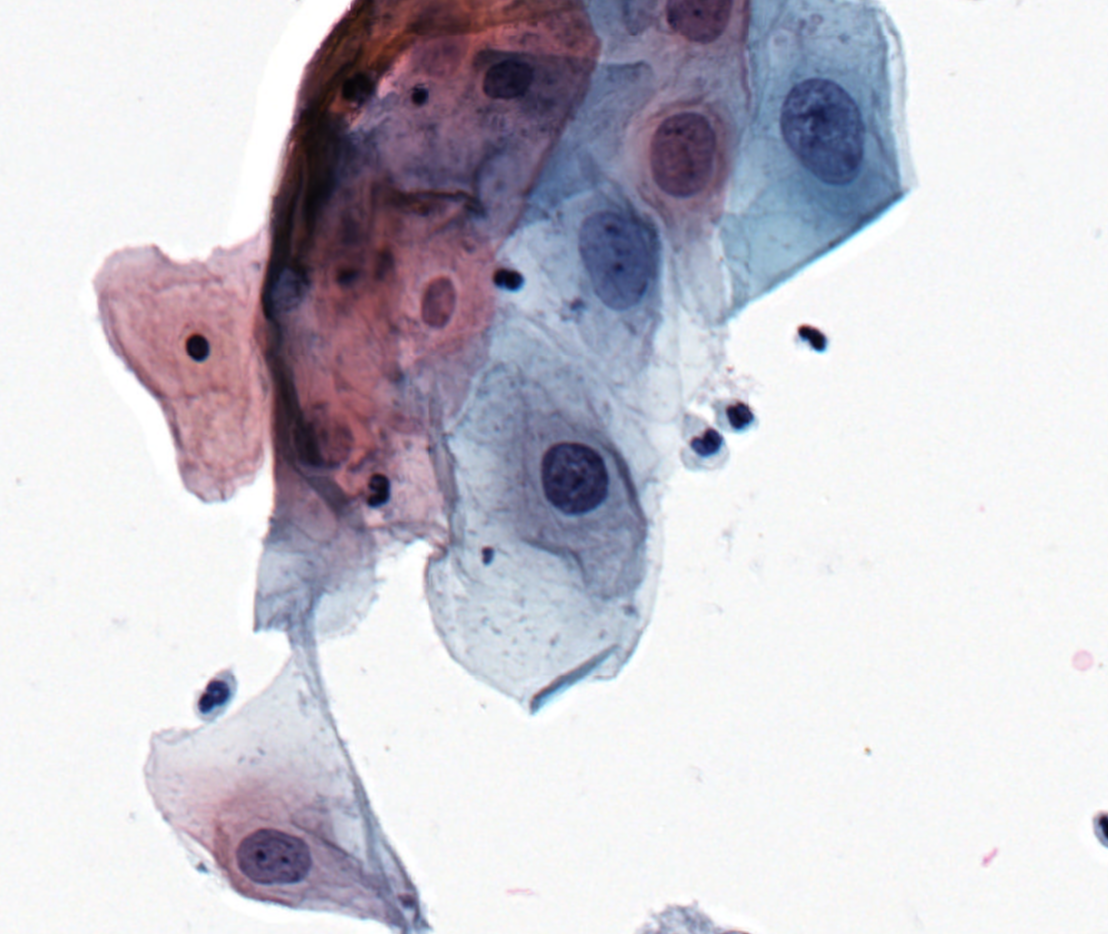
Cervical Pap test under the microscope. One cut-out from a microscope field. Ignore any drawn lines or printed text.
This shows LSIL.